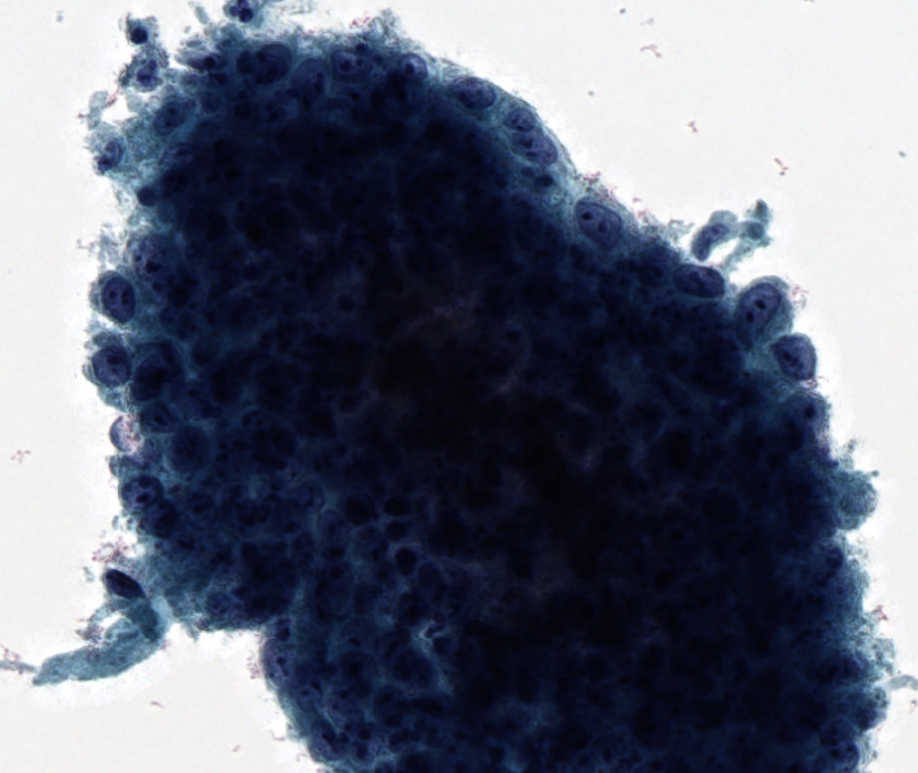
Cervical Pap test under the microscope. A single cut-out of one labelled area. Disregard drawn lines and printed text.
Interpretation: HSIL.